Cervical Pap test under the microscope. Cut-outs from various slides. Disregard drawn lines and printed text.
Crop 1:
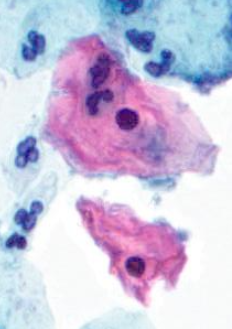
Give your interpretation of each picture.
Seen here: superficial squamous cell(s) (category: normal cellular component).
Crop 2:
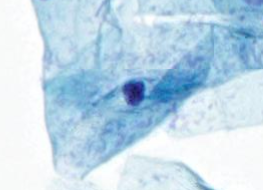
Seen here: ASC-US (category: epithelial cell abnormality, squamous).
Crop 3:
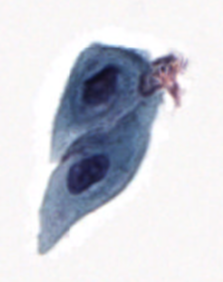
Interpretation: squamous metaplasia.
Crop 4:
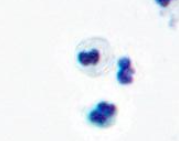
Polymorphonuclear neutrophil(s).
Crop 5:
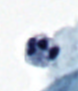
This shows polymorphonuclear neutrophil(s).
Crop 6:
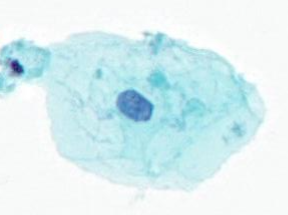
The finding here is intermediate squamous cell(s).